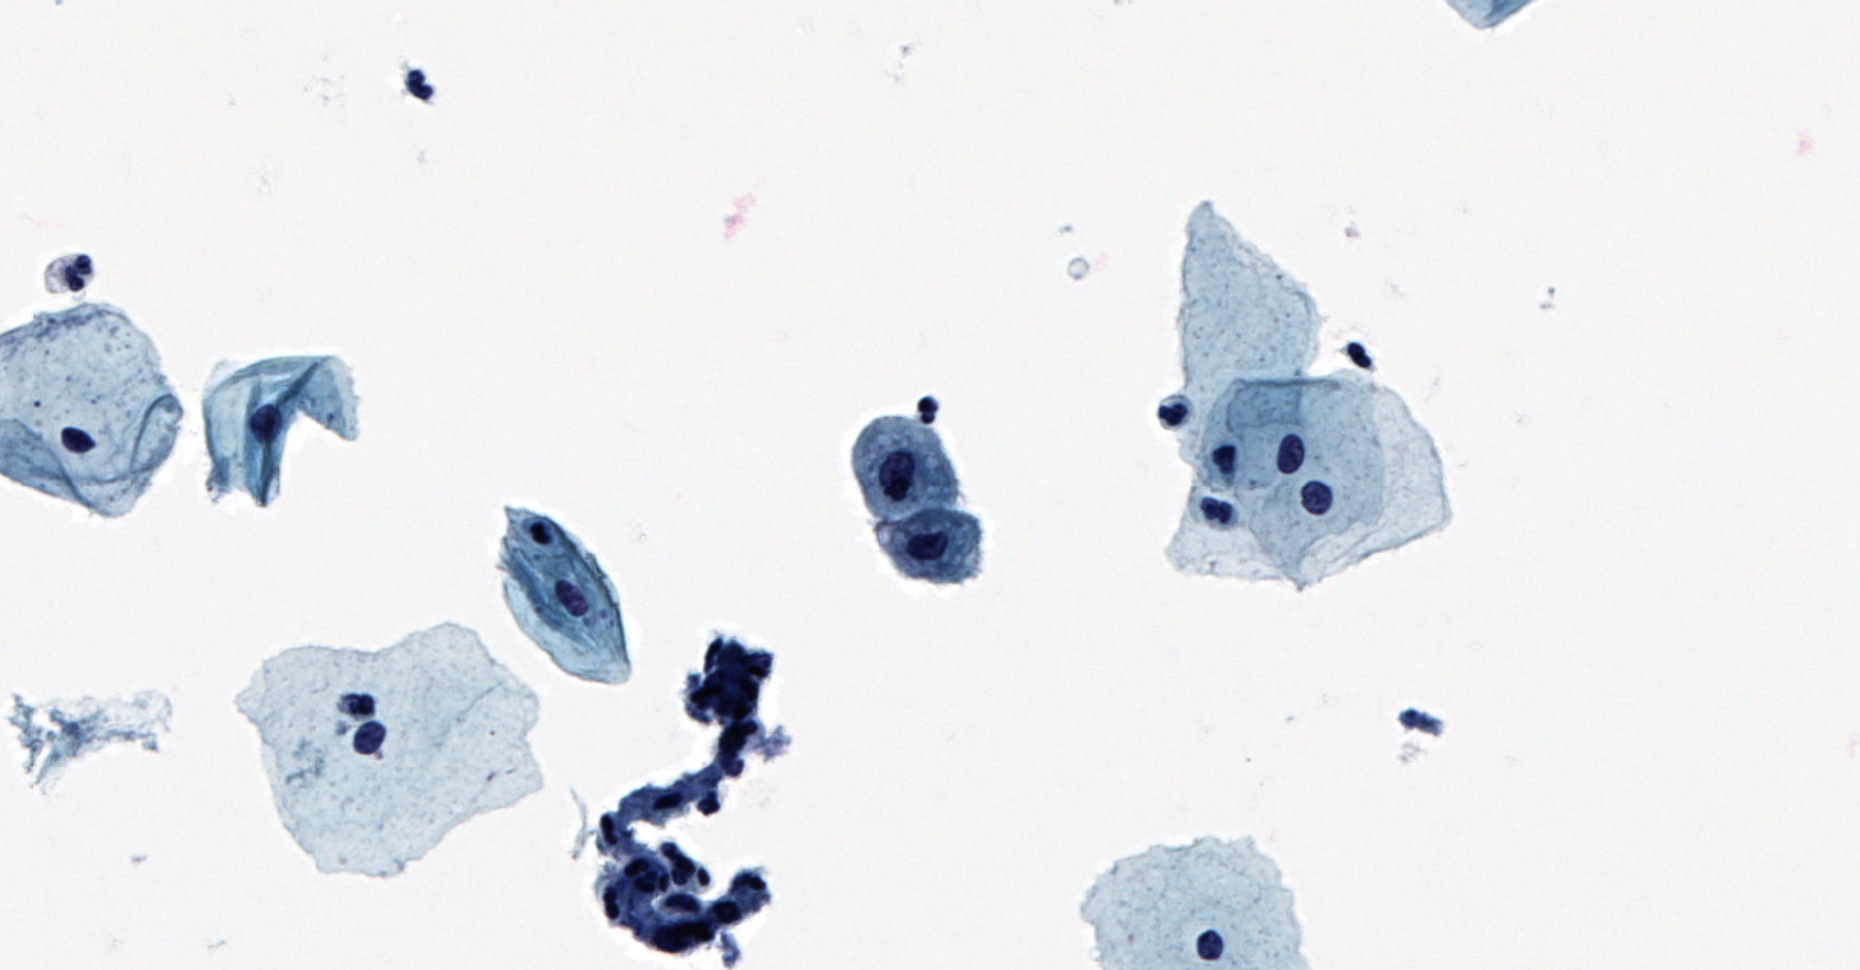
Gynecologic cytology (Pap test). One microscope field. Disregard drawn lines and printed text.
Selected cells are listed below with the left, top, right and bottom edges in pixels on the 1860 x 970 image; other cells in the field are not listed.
- left=6, top=228, right=207, bottom=571: superficial squamous cell(s)
- left=205, top=591, right=612, bottom=897: intermediate squamous cell(s)
- left=387, top=58, right=474, bottom=132: polymorphonuclear neutrophil(s)
- left=629, top=696, right=898, bottom=970: polymorphonuclear neutrophil(s)
- left=837, top=357, right=1047, bottom=648: parabasal cell(s)
- left=1069, top=803, right=1377, bottom=969: intermediate squamous cell(s)
- left=1156, top=230, right=1600, bottom=635: intermediate squamous cell(s)